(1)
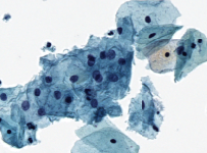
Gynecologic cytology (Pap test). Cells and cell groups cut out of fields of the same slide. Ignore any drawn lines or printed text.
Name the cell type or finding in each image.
This shows intermediate squamous cell(s).
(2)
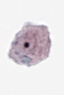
Seen here: superficial squamous cell(s) (category: normal cellular component).